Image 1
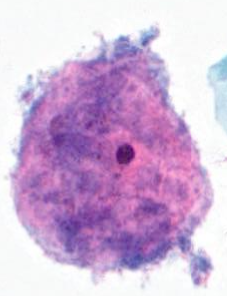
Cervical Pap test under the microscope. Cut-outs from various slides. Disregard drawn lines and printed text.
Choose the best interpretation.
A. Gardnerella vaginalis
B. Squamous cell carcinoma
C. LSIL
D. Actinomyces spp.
A. Gardnerella vaginalis
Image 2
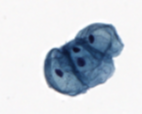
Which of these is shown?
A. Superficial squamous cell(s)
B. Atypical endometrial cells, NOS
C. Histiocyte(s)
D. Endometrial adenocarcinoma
A. Superficial squamous cell(s)